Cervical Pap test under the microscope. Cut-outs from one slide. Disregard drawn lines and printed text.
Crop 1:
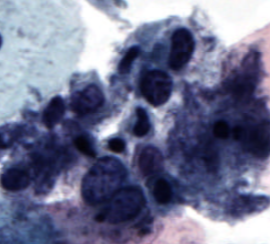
This shows HSIL.
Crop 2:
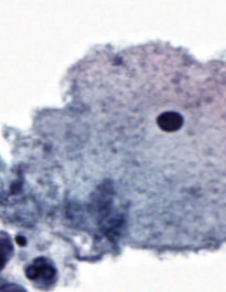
Shift in flora suggestive of bacterial vaginosis. Category: organism.
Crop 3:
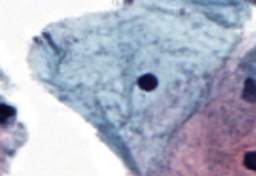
This shows superficial squamous cell(s).
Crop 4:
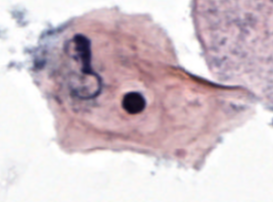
Read as superficial squamous cell(s).
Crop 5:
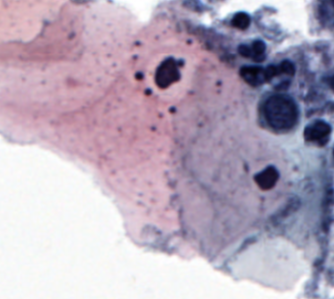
Superficial squamous cell(s). Category: normal cellular component.